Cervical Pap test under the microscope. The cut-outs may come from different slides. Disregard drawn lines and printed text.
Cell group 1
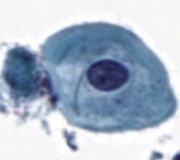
{"finding": "squamous metaplasia", "category": "non-neoplastic finding"}
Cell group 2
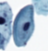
{"finding": "parabasal cell(s)", "category": "normal cellular component"}
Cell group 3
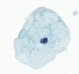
{"finding": "superficial squamous cell(s)", "category": "normal cellular component"}
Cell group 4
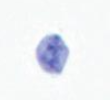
{"finding": "lymphocyte(s)"}
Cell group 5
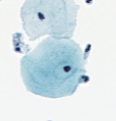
{"finding": "superficial squamous cell(s)", "category": "normal cellular component"}
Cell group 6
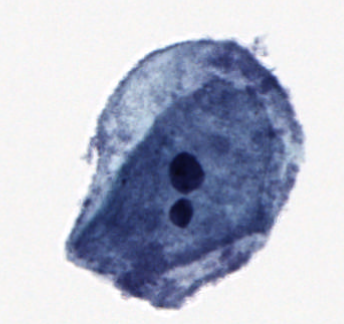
{"finding": "Gardnerella vaginalis", "category": "organism"}
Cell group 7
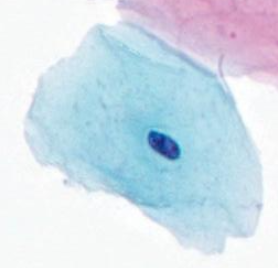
{"finding": "superficial squamous cell(s)", "category": "normal cellular component"}
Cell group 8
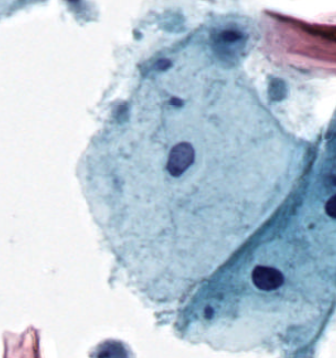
{"finding": "intermediate squamous cell(s)", "category": "normal cellular component"}